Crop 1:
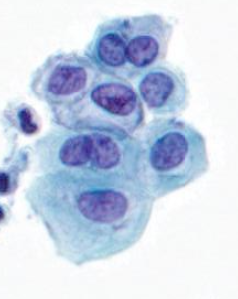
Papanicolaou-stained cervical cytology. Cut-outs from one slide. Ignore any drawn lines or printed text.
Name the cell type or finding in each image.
Interpretation: ASC-H.
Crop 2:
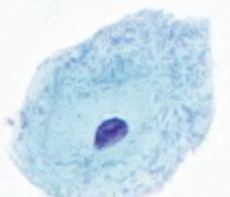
Interpretation: Gardnerella vaginalis.
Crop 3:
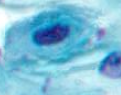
Superficial squamous cell(s).
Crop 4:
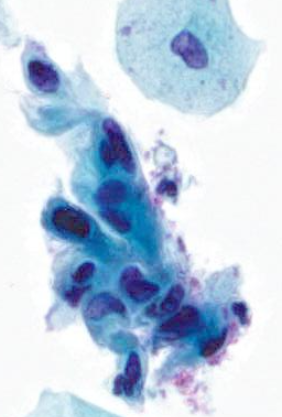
HSIL. Category: epithelial cell abnormality, squamous.
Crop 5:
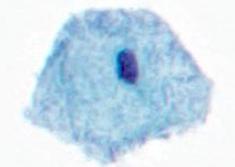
Interpretation: Gardnerella vaginalis.